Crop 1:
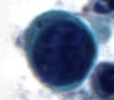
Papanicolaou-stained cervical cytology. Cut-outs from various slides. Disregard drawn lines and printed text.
ASC-H.
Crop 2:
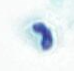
The finding here is polymorphonuclear neutrophil(s).
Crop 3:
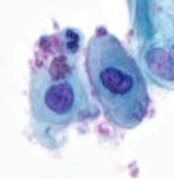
The finding here is atypical squamous cells of undetermined significance (ASC-US).
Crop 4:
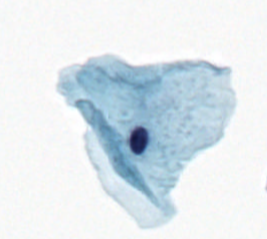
Superficial squamous cell(s). Category: normal cellular component.